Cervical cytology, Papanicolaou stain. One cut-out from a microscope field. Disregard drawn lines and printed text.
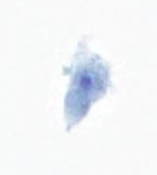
Interpretation: Trichomonas vaginalis.